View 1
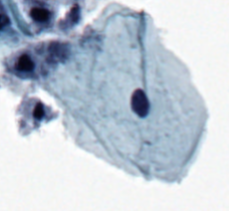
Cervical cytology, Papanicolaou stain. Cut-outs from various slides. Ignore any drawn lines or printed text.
Seen here: intermediate squamous cell(s) (category: normal cellular component).
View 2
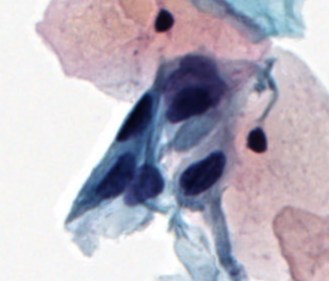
Read as high-grade squamous intraepithelial lesion (HSIL).
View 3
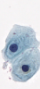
The finding here is intermediate squamous cell(s).
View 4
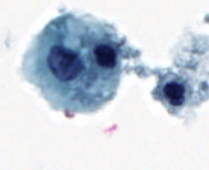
Atypical squamous cells of undetermined significance (ASC-US).
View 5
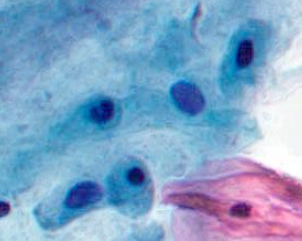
The finding here is squamous metaplasia.
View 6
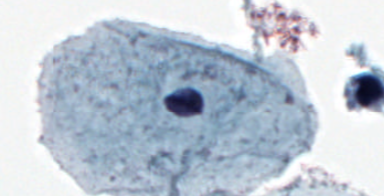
Intermediate squamous cell(s). Category: normal cellular component.
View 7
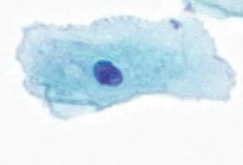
This shows intermediate squamous cell(s).
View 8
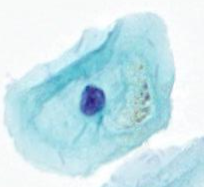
Intermediate squamous cell(s).